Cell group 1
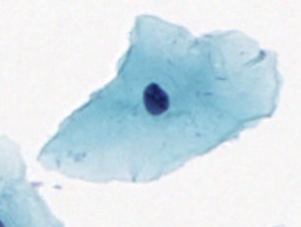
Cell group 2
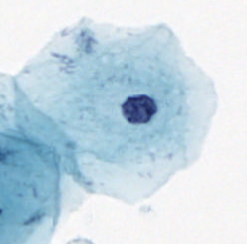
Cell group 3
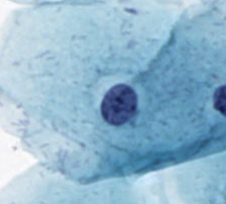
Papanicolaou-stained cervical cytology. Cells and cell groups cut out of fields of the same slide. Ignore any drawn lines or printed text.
Cell group 1: intermediate squamous cell(s)
Cell group 2: intermediate squamous cell(s)
Cell group 3: intermediate squamous cell(s)